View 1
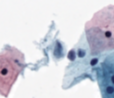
Papanicolaou-stained cervical cytology.
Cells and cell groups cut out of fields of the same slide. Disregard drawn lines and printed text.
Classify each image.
Interpretation: Trichomonas vaginalis.
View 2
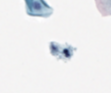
The finding here is Trichomonas vaginalis.
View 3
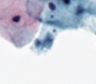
Trichomonas vaginalis.
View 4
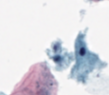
Trichomonas vaginalis. Category: organism.
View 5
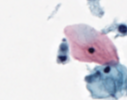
Trichomonas vaginalis. Category: organism.
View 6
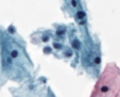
Read as Trichomonas vaginalis.
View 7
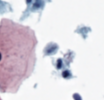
This shows Trichomonas vaginalis.
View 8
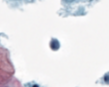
Trichomonas vaginalis.